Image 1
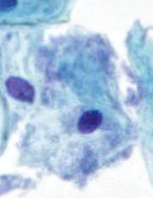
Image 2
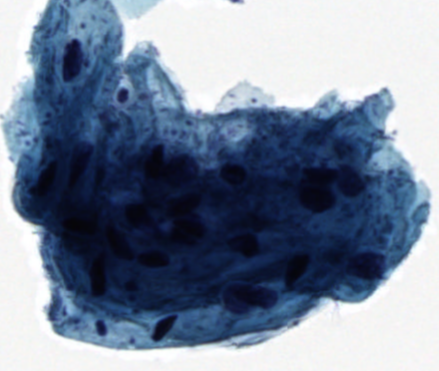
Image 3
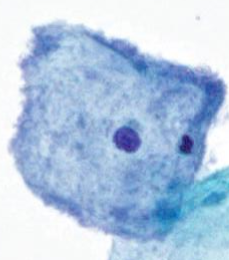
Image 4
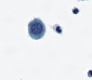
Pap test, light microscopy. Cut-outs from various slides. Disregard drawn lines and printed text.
Image 1: Gardnerella vaginalis
Image 2: intermediate squamous cell(s)
Image 3: Gardnerella vaginalis
Image 4: basal cell(s)